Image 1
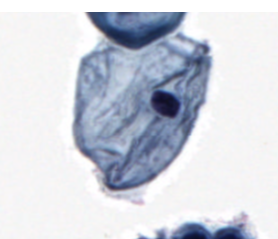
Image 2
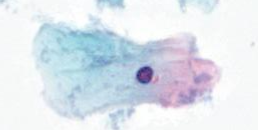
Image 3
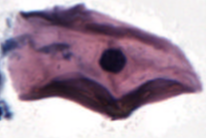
Gynecologic cytology (Pap test).
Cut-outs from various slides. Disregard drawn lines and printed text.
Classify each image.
Image 1: intermediate squamous cell(s)
Image 2: superficial squamous cell(s)
Image 3: superficial squamous cell(s)